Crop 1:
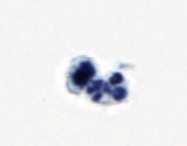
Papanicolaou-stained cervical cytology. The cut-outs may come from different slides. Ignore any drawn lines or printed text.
{"finding": "neutrophil(s)"}
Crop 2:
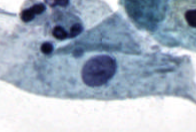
{"finding": "intermediate squamous cell(s)", "category": "normal cellular component"}
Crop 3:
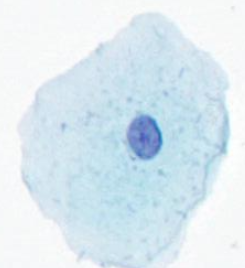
{"finding": "intermediate squamous cell(s)", "category": "normal cellular component"}
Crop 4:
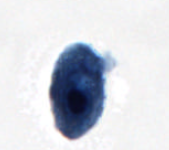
{"finding": "parabasal cell(s)", "category": "normal cellular component"}
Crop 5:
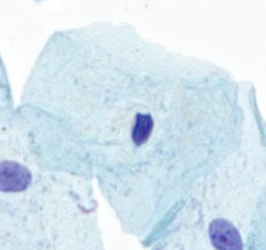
{"finding": "superficial squamous cell(s)", "category": "normal cellular component"}
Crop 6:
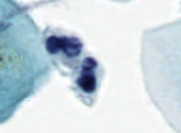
{"finding": "neutrophil(s)"}